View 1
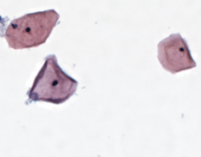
Cervical cytology, Papanicolaou stain.
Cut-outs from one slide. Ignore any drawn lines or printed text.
Finding: superficial squamous cell(s)
Category: normal cellular component
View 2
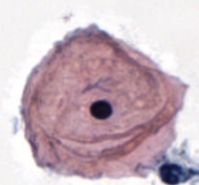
Finding: superficial squamous cell(s)
Category: normal cellular component
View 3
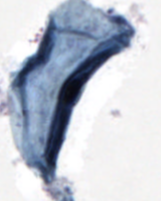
Finding: intermediate squamous cell(s)
Category: normal cellular component
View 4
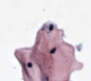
Finding: superficial squamous cell(s)
Category: normal cellular component
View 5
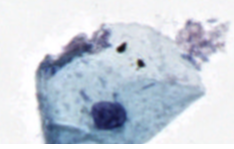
Finding: intermediate squamous cell(s)
Category: normal cellular component